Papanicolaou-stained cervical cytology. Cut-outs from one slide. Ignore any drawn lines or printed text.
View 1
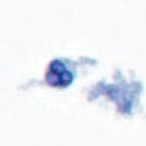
{"finding": "neutrophil(s)"}
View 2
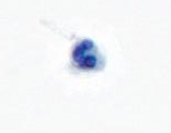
{"finding": "neutrophil(s)"}